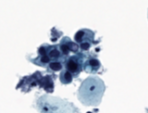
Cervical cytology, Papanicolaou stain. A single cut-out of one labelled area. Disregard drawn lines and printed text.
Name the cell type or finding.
Seen here: atypical squamous cells, cannot exclude HSIL (ASC-H) (category: epithelial cell abnormality, squamous).